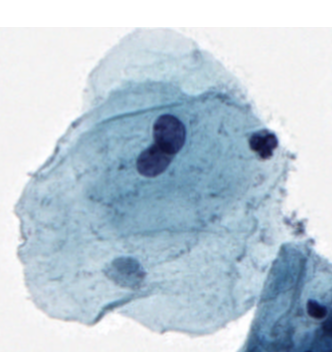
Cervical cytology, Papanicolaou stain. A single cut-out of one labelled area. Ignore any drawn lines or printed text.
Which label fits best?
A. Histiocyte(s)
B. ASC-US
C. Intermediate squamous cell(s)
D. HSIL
C. Intermediate squamous cell(s)